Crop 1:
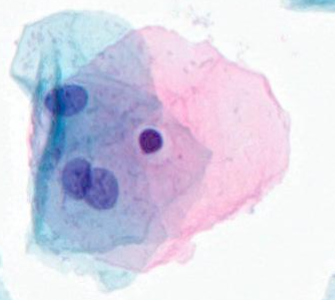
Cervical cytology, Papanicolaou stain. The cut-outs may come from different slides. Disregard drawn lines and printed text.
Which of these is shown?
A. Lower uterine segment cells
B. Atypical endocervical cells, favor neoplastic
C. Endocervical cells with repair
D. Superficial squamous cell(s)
D. Superficial squamous cell(s)
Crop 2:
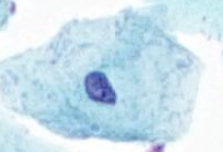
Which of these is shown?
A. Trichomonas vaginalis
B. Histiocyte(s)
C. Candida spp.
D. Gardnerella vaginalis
D. Gardnerella vaginalis
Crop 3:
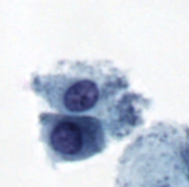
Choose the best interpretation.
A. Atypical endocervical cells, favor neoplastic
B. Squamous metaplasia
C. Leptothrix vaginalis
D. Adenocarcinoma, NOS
B. Squamous metaplasia